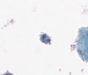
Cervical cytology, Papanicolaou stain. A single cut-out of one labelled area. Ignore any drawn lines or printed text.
Interpretation: Trichomonas vaginalis.